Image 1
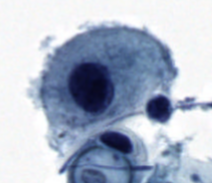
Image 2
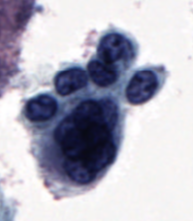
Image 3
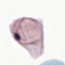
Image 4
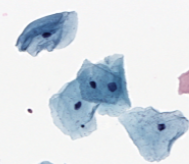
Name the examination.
Pap test, light microscopy.
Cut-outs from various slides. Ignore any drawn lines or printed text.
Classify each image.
Image 1: squamous metaplasia
Image 2: HSV-infected cell(s)
Image 3: superficial squamous cell(s)
Image 4: superficial squamous cell(s)